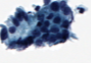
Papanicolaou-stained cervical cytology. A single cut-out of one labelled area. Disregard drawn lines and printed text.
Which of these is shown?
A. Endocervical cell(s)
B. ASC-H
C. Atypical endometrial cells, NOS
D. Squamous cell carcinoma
A. Endocervical cell(s)